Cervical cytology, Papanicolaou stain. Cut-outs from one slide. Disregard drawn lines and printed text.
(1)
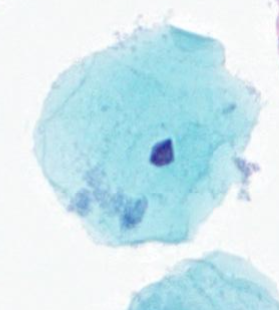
Finding: superficial squamous cell(s)
Category: normal cellular component
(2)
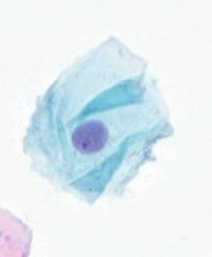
Finding: intermediate squamous cell(s)
Category: normal cellular component